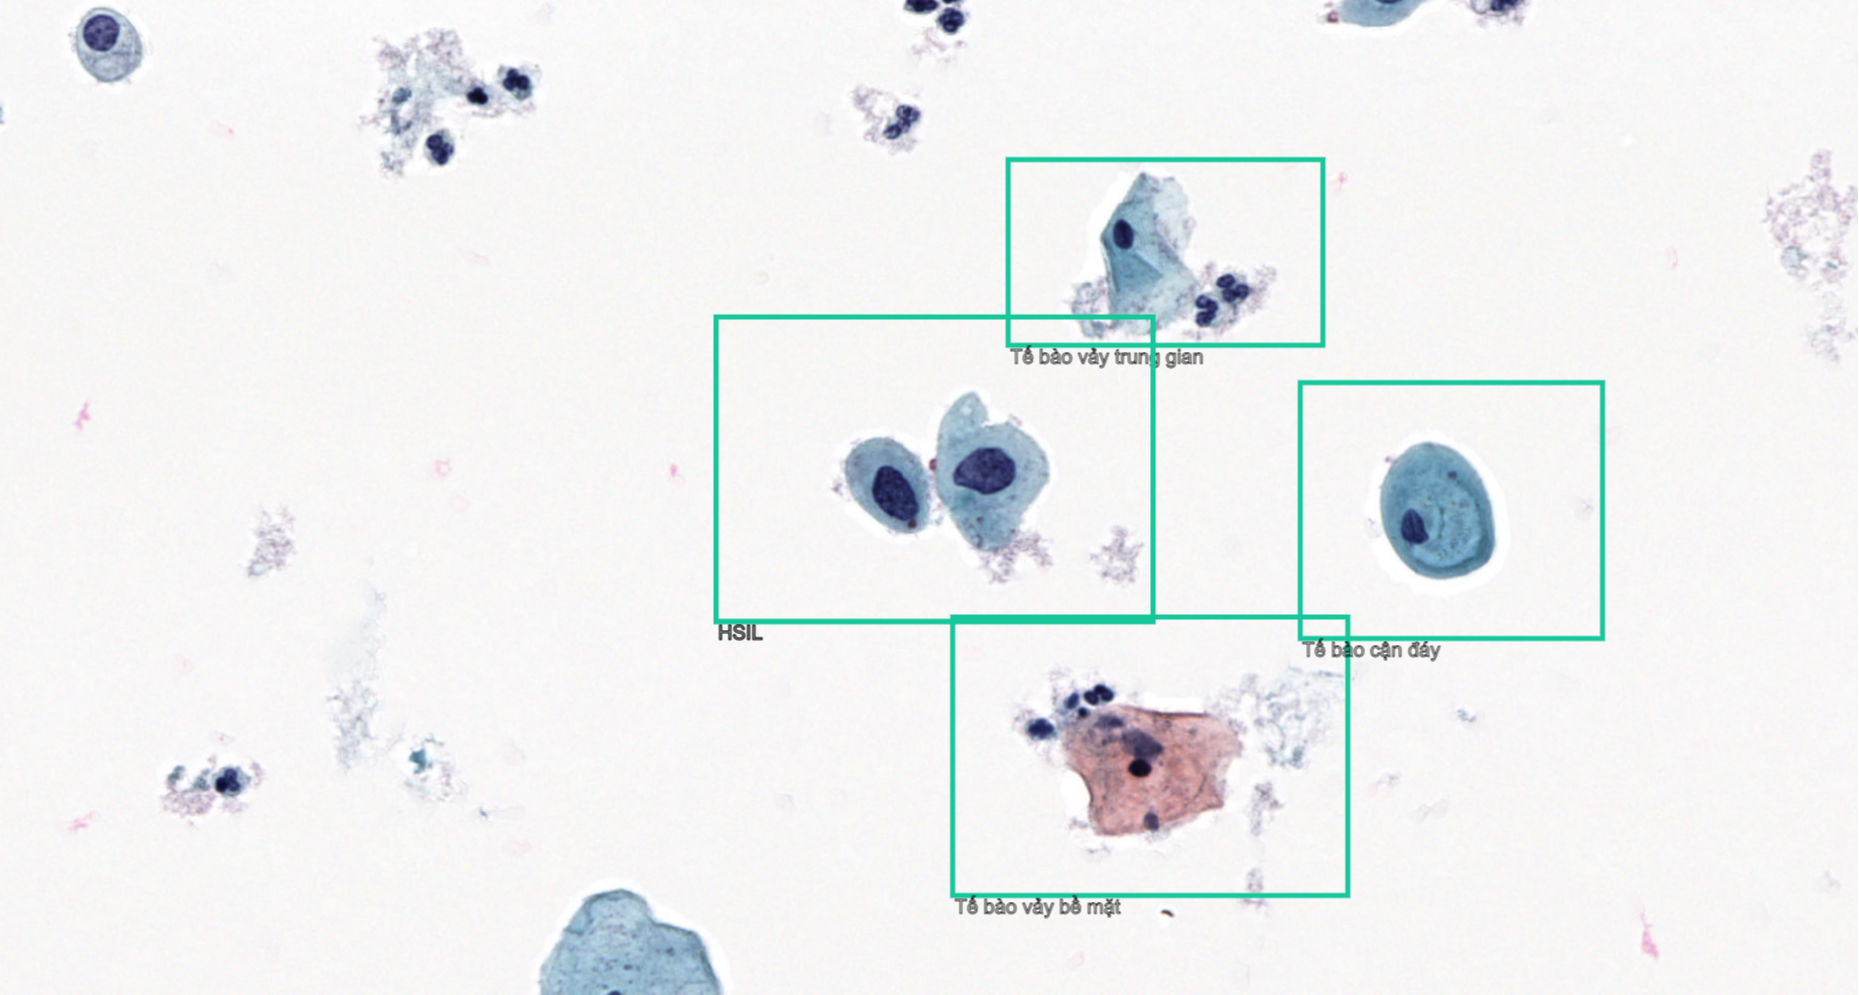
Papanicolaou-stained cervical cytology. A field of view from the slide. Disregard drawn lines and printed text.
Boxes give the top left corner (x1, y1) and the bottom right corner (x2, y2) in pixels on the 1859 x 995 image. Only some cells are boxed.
1. Neutrophil(s): x1=324, y1=6, x2=693, y2=225
2. High-grade squamous intraepithelial lesion (HSIL): x1=717, y1=317, x2=1154, y2=622
3. Parabasal cell(s): x1=1301, y1=383, x2=1603, y2=639